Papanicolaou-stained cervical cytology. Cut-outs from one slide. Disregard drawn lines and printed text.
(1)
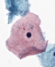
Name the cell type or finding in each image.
The finding here is superficial squamous cell(s).
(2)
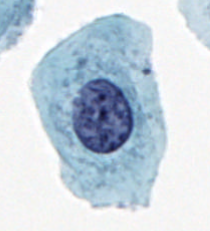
This shows LSIL.
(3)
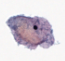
Read as superficial squamous cell(s).
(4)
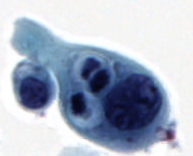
Interpretation: atypical squamous cells, cannot exclude HSIL (ASC-H).